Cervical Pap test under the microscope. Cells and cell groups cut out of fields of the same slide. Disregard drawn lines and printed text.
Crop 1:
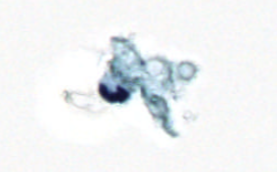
{"finding": "neutrophil(s)"}
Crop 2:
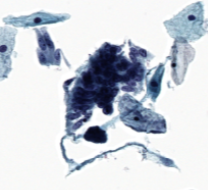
{"finding": "atypical glandular cells, favor neoplastic", "category": "epithelial cell abnormality, glandular"}
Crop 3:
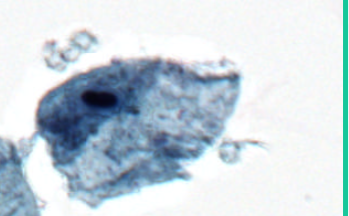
{"finding": "superficial squamous cell(s)", "category": "normal cellular component"}
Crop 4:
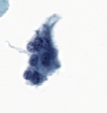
{"finding": "atypical glandular cells, favor neoplastic", "category": "epithelial cell abnormality, glandular"}